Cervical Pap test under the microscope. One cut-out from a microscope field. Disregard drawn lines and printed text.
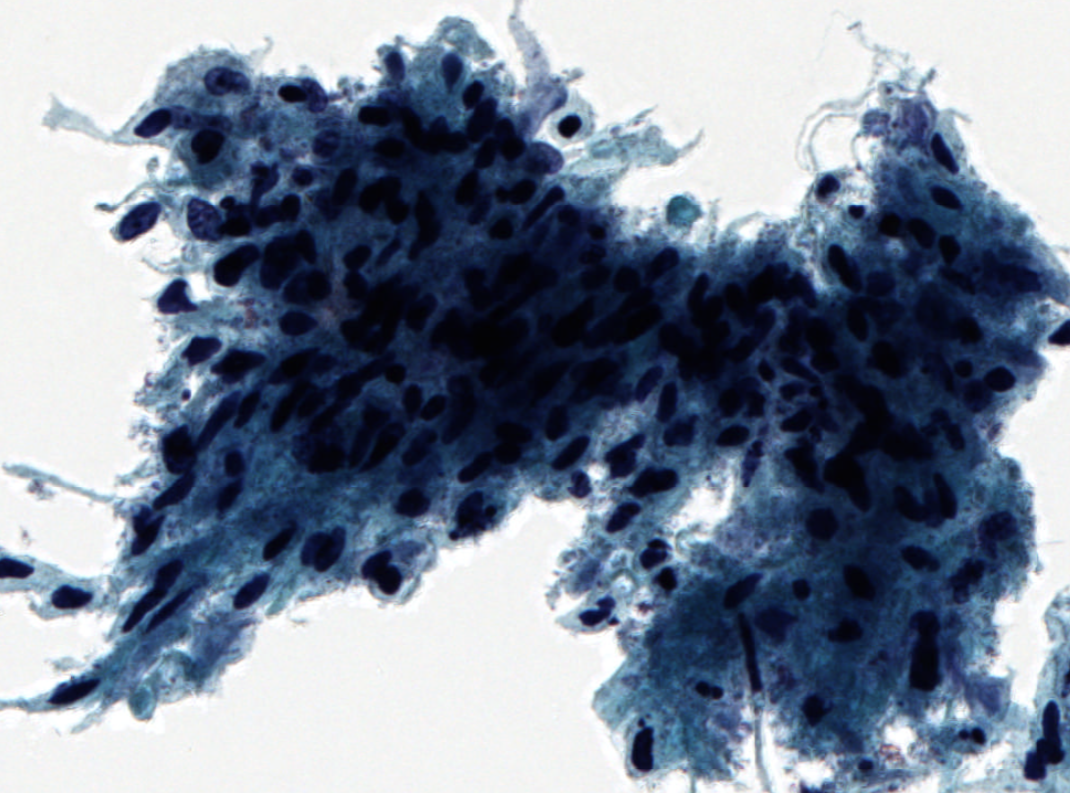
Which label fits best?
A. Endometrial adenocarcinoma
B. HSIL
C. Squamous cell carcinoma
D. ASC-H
C. Squamous cell carcinoma